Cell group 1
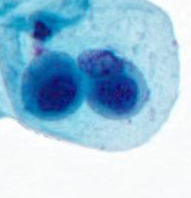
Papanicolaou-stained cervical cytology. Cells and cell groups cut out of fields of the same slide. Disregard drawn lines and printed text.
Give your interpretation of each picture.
Interpretation: atypical squamous cells, cannot exclude HSIL (ASC-H).
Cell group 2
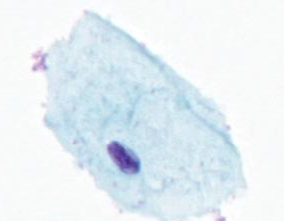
This shows intermediate squamous cell(s).
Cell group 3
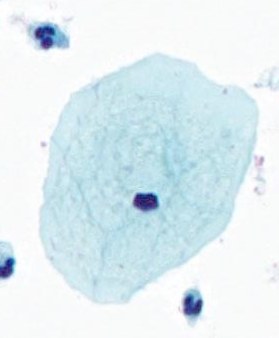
Interpretation: superficial squamous cell(s).
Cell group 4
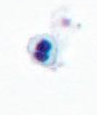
Interpretation: neutrophil(s).
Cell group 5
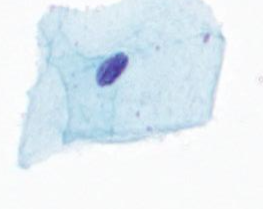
Intermediate squamous cell(s). Category: normal cellular component.